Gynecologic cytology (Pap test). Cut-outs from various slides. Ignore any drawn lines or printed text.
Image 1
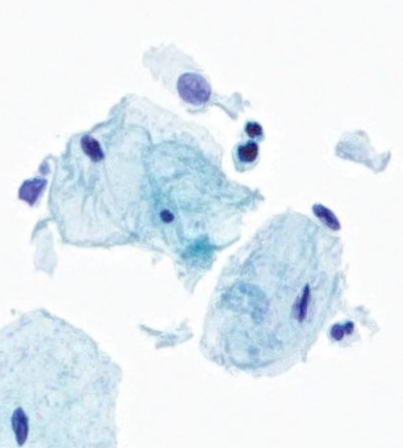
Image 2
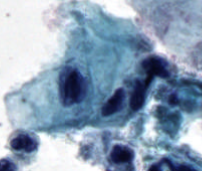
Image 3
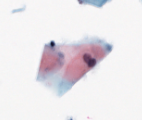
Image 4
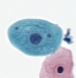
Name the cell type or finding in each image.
Image 1: superficial squamous cell(s)
Image 2: intermediate squamous cell(s)
Image 3: keratotic change
Image 4: squamous metaplasia